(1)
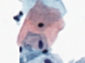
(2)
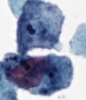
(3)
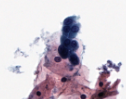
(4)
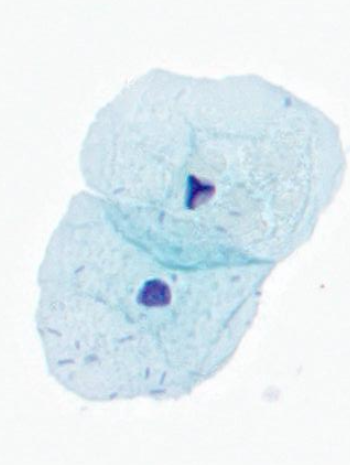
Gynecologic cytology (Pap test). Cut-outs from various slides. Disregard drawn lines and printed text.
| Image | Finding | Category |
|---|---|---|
| 1 | superficial squamous cell(s) | normal cellular component |
| 2 | shift in flora suggestive of bacterial vaginosis | organism |
| 3 | endocervical cell(s) | normal cellular component |
| 4 | intermediate squamous cell(s) | normal cellular component |